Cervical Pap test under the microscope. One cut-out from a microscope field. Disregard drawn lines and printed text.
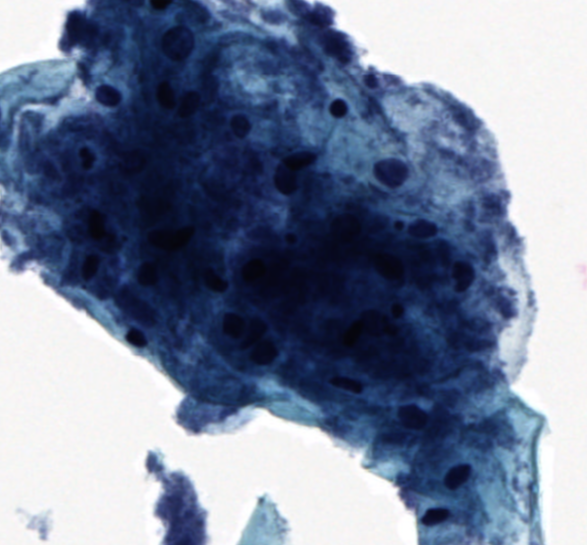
The finding here is shift in flora suggestive of bacterial vaginosis.